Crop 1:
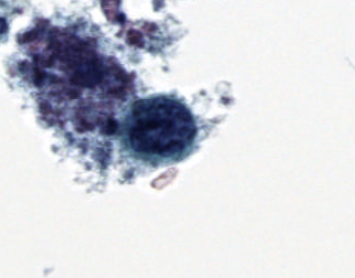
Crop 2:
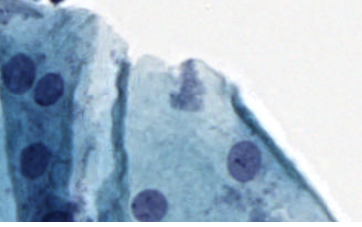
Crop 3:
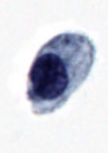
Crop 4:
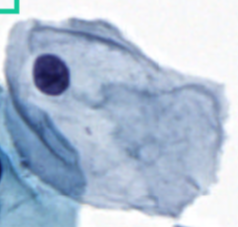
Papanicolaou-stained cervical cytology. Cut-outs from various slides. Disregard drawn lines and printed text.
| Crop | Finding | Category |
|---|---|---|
| 1 | HSIL | epithelial cell abnormality, squamous |
| 2 | intermediate squamous cell(s) | normal cellular component |
| 3 | HSIL | epithelial cell abnormality, squamous |
| 4 | intermediate squamous cell(s) | normal cellular component |